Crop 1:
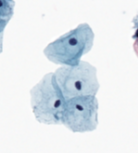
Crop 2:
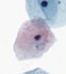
Cervical Pap test under the microscope.
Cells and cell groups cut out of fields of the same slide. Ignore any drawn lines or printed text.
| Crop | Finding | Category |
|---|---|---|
| 1 | superficial squamous cell(s) | normal cellular component |
| 2 | superficial squamous cell(s) | normal cellular component |